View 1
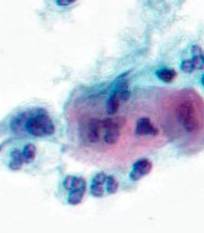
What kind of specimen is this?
Cervical Pap test under the microscope.
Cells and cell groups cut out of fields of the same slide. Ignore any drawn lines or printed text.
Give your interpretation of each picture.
This shows polymorphonuclear neutrophil(s).
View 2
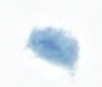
The finding here is Trichomonas vaginalis.
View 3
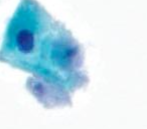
Trichomonas vaginalis. Category: organism.